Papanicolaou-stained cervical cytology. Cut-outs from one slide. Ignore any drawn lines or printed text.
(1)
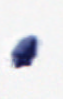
This shows lymphocyte(s).
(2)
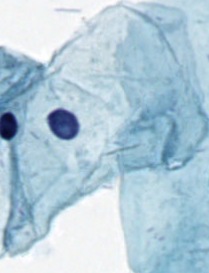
This shows intermediate squamous cell(s).